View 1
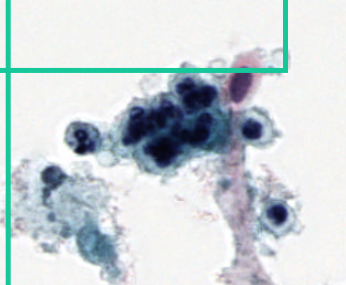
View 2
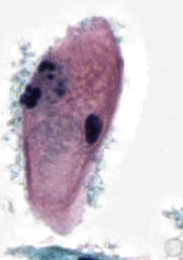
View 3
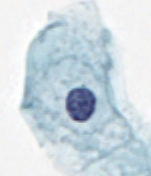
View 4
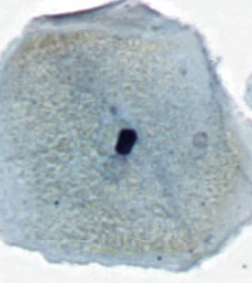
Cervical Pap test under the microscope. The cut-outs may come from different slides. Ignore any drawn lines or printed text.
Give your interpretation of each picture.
View 1: high-grade squamous intraepithelial lesion (HSIL)
View 2: superficial squamous cell(s)
View 3: intermediate squamous cell(s)
View 4: superficial squamous cell(s)